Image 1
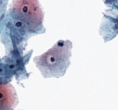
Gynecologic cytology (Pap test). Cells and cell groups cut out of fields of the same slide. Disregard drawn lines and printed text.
Squamous cell(s) with a perinuclear halo.
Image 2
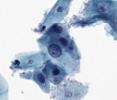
ASC-US.
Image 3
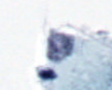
Interpretation: Trichomonas vaginalis.